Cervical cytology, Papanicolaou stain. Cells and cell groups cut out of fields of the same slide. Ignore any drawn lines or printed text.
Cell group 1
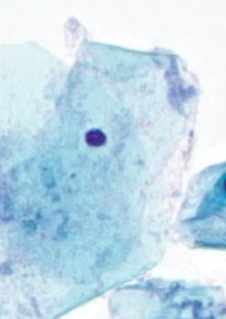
Finding: superficial squamous cell(s)
Category: normal cellular component
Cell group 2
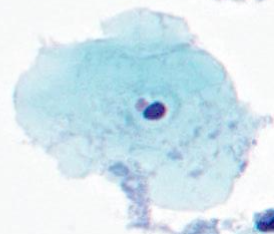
Finding: superficial squamous cell(s)
Category: normal cellular component
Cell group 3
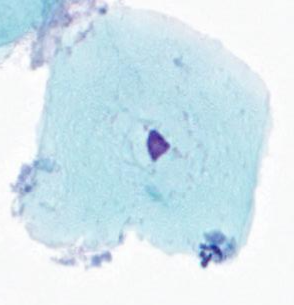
Finding: superficial squamous cell(s)
Category: normal cellular component
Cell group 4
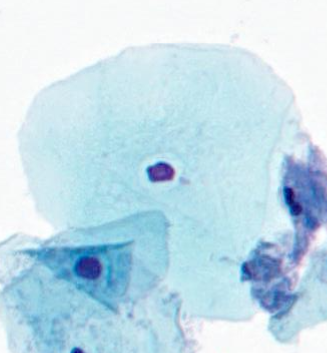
Finding: superficial squamous cell(s)
Category: normal cellular component
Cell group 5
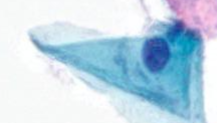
Finding: intermediate squamous cell(s)
Category: normal cellular component
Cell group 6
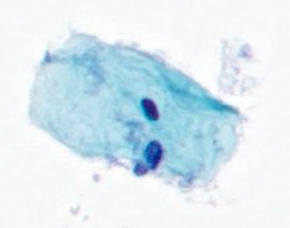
Finding: superficial squamous cell(s)
Category: normal cellular component